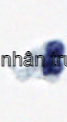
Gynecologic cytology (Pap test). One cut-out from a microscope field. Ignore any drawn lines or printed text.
This shows neutrophil(s).